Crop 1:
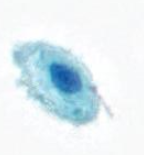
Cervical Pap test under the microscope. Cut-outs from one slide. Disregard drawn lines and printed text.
Finding: squamous metaplasia
Category: non-neoplastic finding
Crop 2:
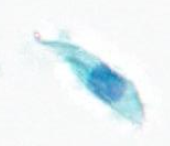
Finding: squamous metaplasia
Category: non-neoplastic finding
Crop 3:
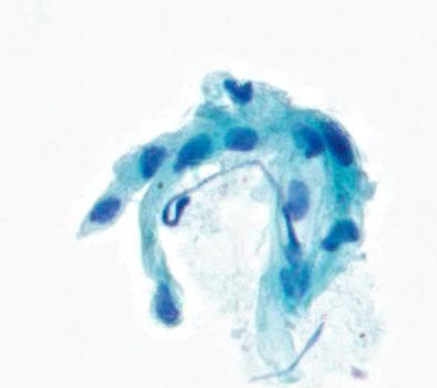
Finding: squamous metaplasia
Category: non-neoplastic finding
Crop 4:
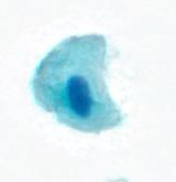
Finding: squamous metaplasia
Category: non-neoplastic finding
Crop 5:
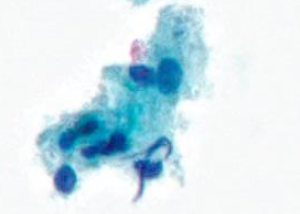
Finding: squamous metaplasia
Category: non-neoplastic finding